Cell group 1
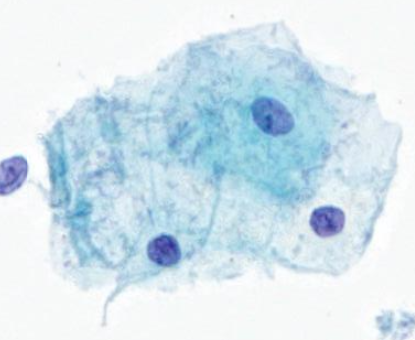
Papanicolaou-stained cervical cytology.
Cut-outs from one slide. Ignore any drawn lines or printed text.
Read as intermediate squamous cell(s).
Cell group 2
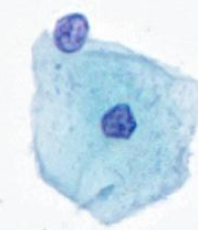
This shows intermediate squamous cell(s).